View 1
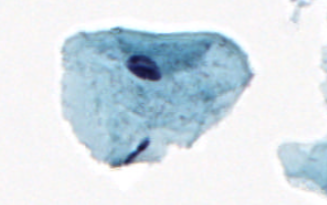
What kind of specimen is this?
Pap test, light microscopy.
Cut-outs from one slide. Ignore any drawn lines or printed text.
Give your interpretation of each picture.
Read as intermediate squamous cell(s).
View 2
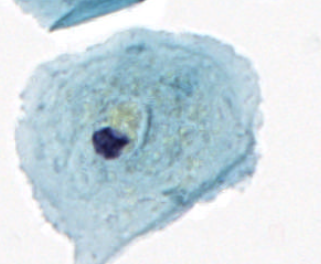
Intermediate squamous cell(s). Category: normal cellular component.